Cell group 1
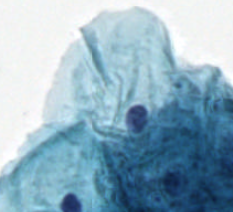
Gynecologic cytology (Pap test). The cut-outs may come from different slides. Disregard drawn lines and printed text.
Finding: intermediate squamous cell(s)
Category: normal cellular component
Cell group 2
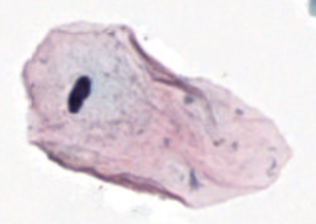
Finding: superficial squamous cell(s)
Category: normal cellular component
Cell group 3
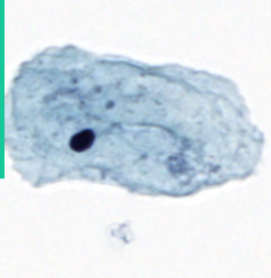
Finding: superficial squamous cell(s)
Category: normal cellular component
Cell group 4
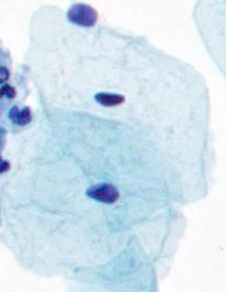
Finding: superficial squamous cell(s)
Category: normal cellular component
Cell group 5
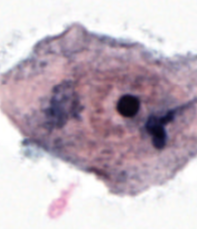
Finding: superficial squamous cell(s)
Category: normal cellular component